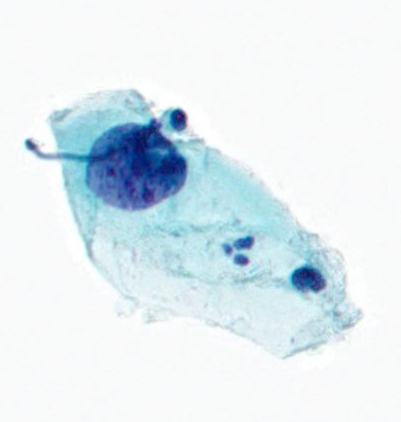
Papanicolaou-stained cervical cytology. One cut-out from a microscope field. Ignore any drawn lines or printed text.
Finding: LSIL
Category: epithelial cell abnormality, squamous